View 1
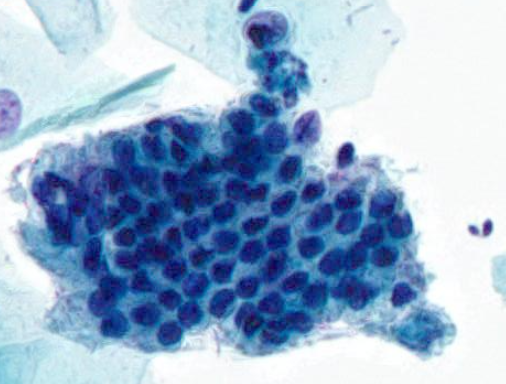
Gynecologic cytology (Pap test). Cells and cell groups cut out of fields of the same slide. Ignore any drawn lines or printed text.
Interpretation: endocervical glandular cell(s).
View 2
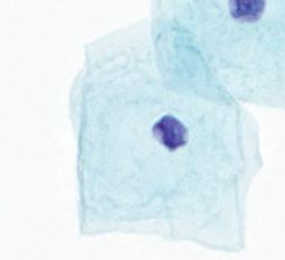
Interpretation: superficial squamous cell(s).
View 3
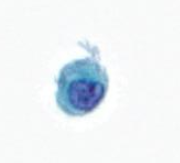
This shows squamous metaplasia.
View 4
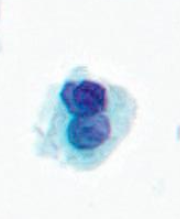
Seen here: squamous metaplasia (category: non-neoplastic finding).